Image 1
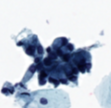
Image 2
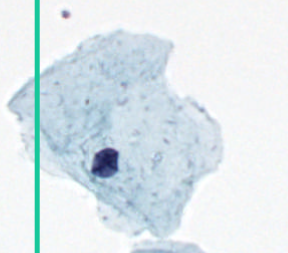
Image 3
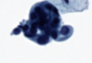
Papanicolaou-stained cervical cytology.
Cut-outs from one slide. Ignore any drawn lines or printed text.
Image 1: endocervical cell(s)
Image 2: intermediate squamous cell(s)
Image 3: squamous metaplasia